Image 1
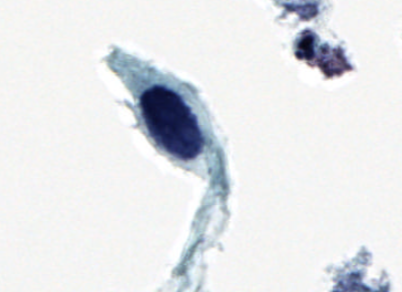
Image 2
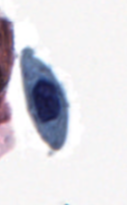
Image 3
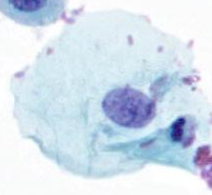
Papanicolaou-stained cervical cytology.
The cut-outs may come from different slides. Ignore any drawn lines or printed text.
Image 1: high-grade squamous intraepithelial lesion (HSIL)
Image 2: squamous metaplasia
Image 3: atypical squamous cells of undetermined significance (ASC-US)